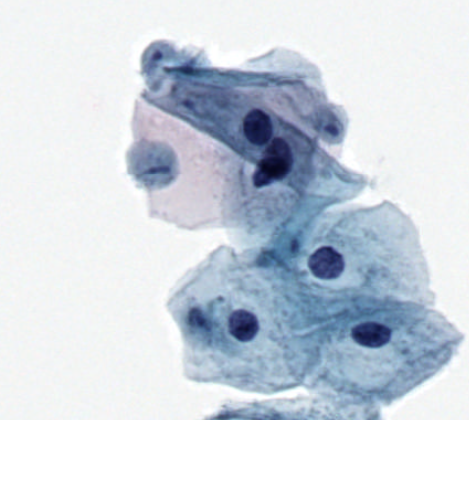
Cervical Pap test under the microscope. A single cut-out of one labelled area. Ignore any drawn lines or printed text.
{"finding": "intermediate squamous cell(s)", "category": "normal cellular component"}